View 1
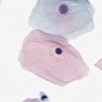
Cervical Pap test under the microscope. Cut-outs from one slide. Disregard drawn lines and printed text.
Finding: superficial squamous cell(s)
Category: normal cellular component
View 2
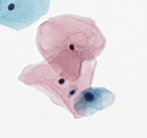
Finding: superficial squamous cell(s)
Category: normal cellular component
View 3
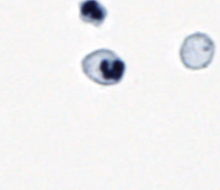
Finding: neutrophil(s)
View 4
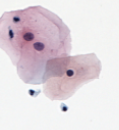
Finding: superficial squamous cell(s)
Category: normal cellular component